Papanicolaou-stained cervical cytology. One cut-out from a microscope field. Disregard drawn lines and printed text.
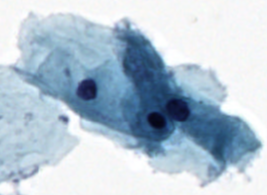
Interpretation: intermediate squamous cell(s).